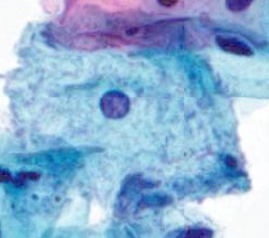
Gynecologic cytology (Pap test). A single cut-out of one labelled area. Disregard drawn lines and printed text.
Finding: Gardnerella vaginalis (shift in flora suggestive of bacterial vaginosis)
Category: organism